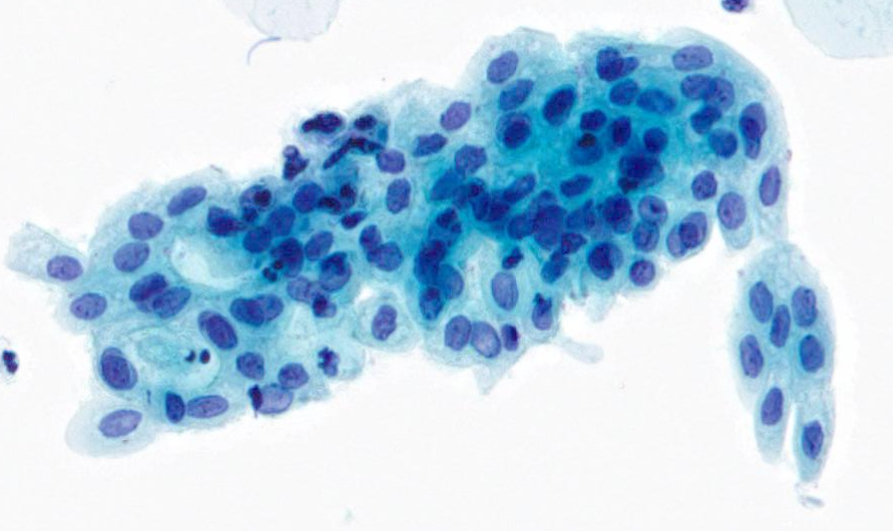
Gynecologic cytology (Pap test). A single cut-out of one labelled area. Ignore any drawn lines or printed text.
{"finding": "squamous metaplasia", "category": "non-neoplastic finding"}